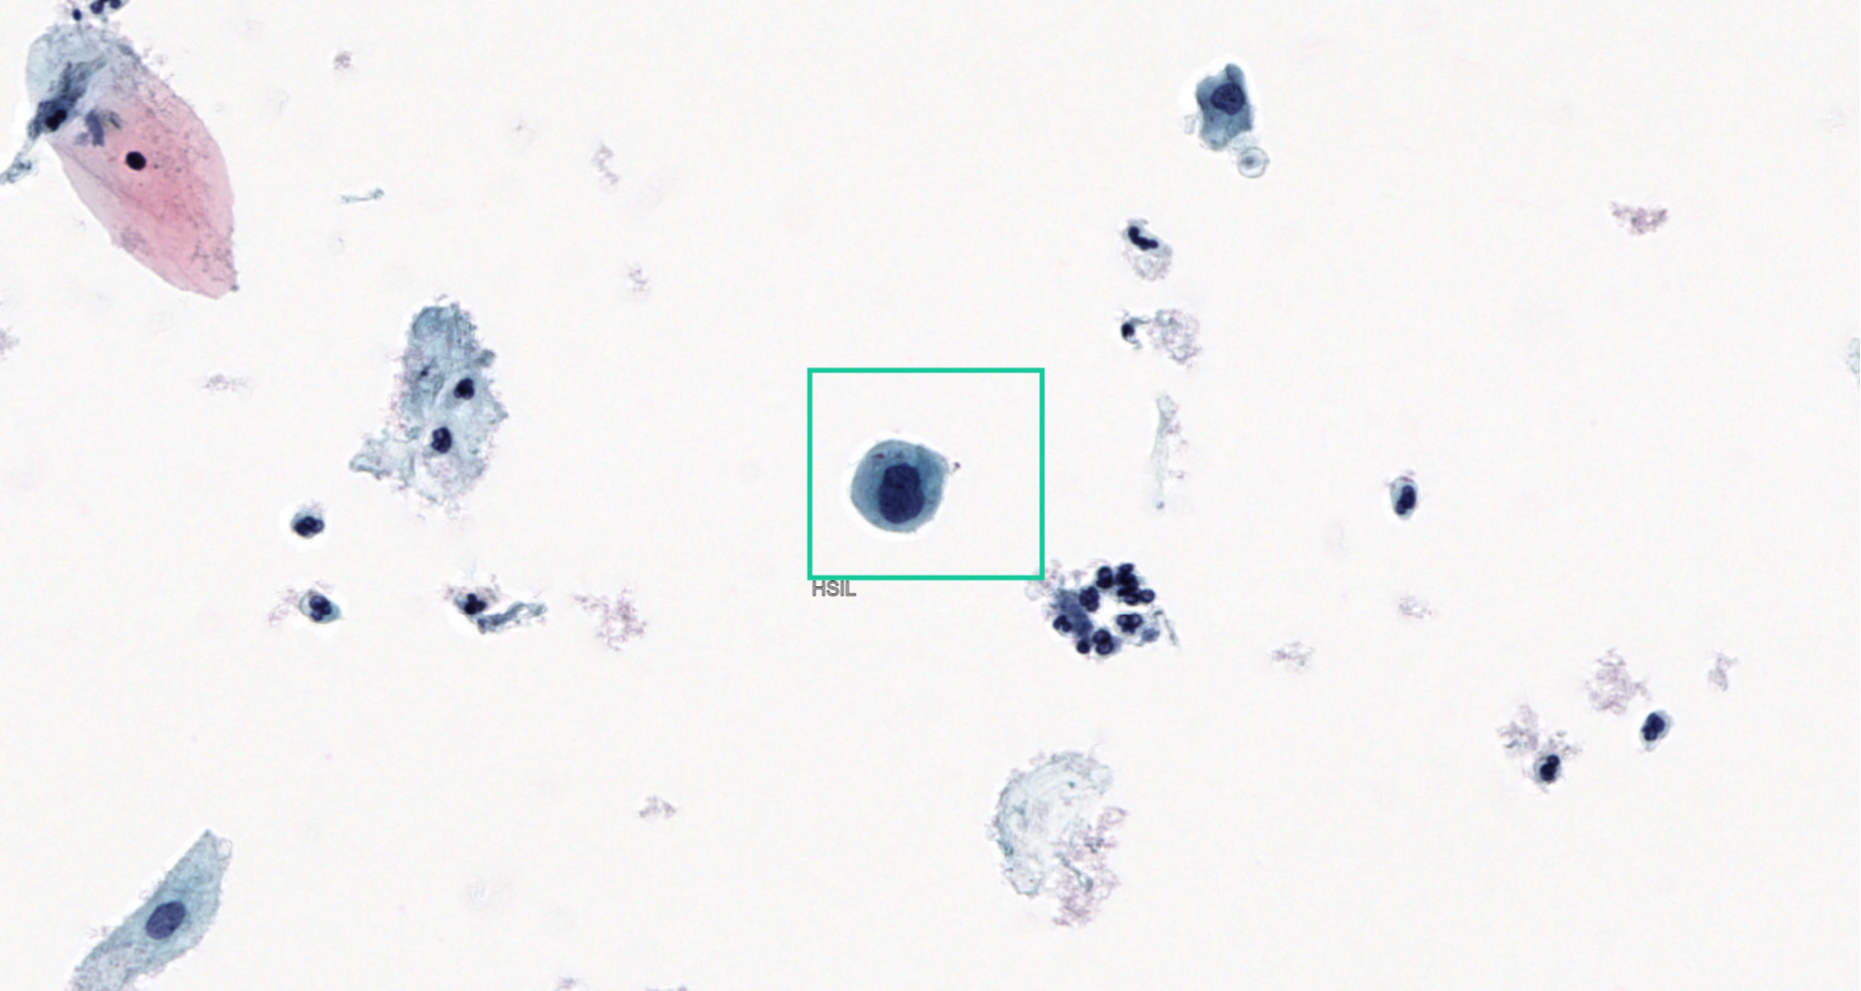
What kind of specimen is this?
Papanicolaou-stained cervical cytology.
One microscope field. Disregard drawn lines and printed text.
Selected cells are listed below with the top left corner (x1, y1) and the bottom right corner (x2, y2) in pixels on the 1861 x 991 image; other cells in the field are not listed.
- x1=1, y1=16, x2=358, y2=323: superficial squamous cell(s)
- x1=810, y1=371, x2=1043, y2=578: HSIL
- x1=1006, y1=526, x2=1323, y2=769: polymorphonuclear neutrophil(s)